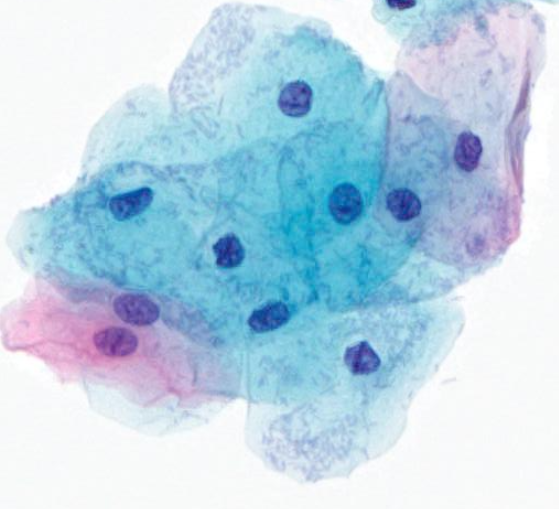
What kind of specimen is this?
Cervical cytology, Papanicolaou stain.
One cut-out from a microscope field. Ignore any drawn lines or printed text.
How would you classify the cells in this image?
Seen here: intermediate squamous cell(s) (category: normal cellular component).